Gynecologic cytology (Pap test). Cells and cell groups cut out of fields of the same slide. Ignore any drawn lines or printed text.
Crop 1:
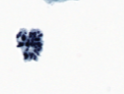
The finding here is polymorphonuclear neutrophil(s).
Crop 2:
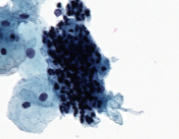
The finding here is polymorphonuclear neutrophil(s).
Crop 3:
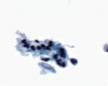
Interpretation: polymorphonuclear neutrophil(s).
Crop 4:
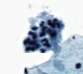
This shows polymorphonuclear neutrophil(s).